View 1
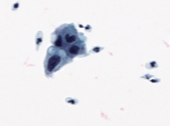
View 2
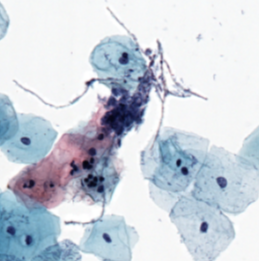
Cervical cytology, Papanicolaou stain.
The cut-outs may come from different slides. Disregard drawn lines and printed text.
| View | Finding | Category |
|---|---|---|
| 1 | HSIL | epithelial cell abnormality, squamous |
| 2 | Candida spp. | organism |